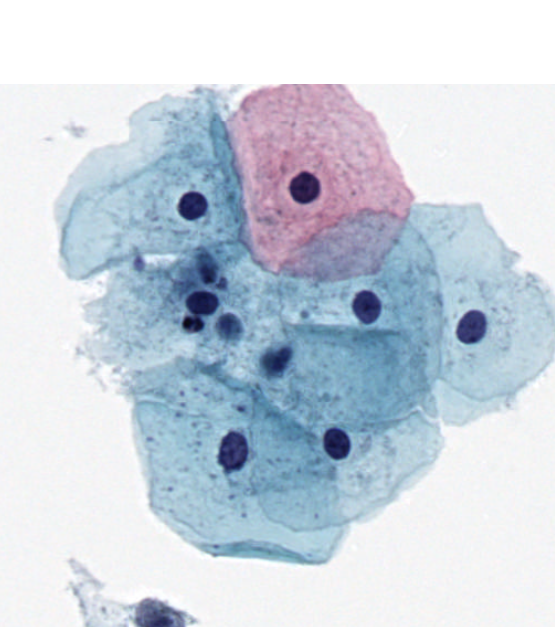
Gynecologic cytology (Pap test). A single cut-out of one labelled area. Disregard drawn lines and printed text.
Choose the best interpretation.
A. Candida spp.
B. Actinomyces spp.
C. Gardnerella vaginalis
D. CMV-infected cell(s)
C. Gardnerella vaginalis